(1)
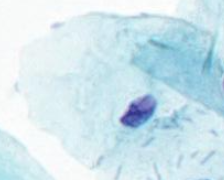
Papanicolaou-stained cervical cytology.
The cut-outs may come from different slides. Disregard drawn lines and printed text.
{"finding": "superficial squamous cell(s)", "category": "normal cellular component"}
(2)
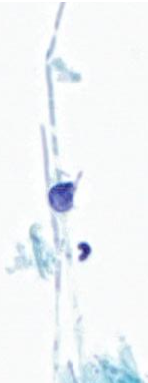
{"finding": "Candida spp.", "category": "organism"}
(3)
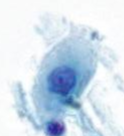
{"finding": "intermediate squamous cell(s)", "category": "normal cellular component"}
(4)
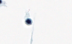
{"finding": "neutrophil(s)"}
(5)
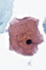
{"finding": "superficial squamous cell(s)", "category": "normal cellular component"}
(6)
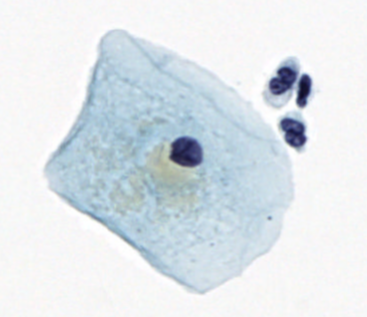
{"finding": "intermediate squamous cell(s)", "category": "normal cellular component"}